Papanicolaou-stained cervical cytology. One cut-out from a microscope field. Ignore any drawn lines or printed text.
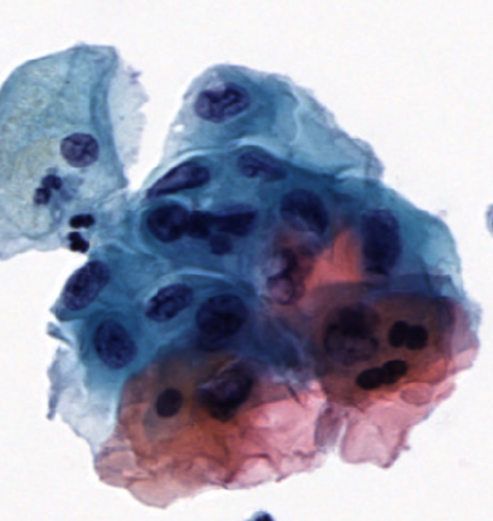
The finding here is LSIL.